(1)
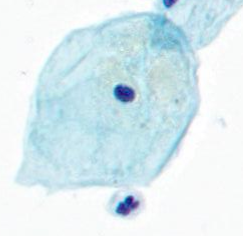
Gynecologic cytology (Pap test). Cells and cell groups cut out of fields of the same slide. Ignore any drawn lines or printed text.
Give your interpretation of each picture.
Interpretation: superficial squamous cell(s).
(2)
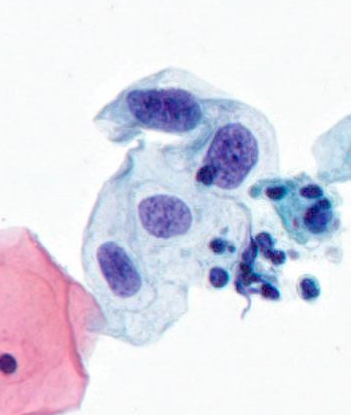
Interpretation: low-grade squamous intraepithelial lesion (LSIL).
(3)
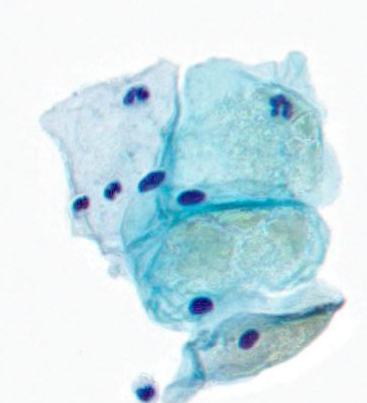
Superficial squamous cell(s). Category: normal cellular component.
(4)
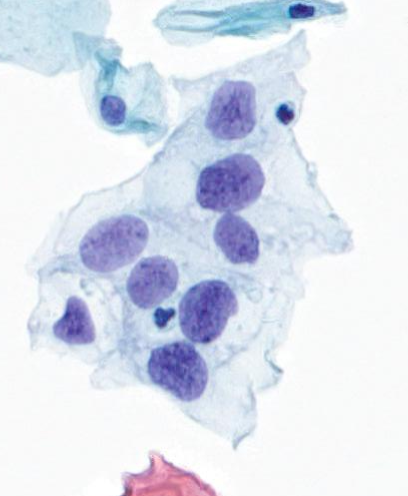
The finding here is low-grade squamous intraepithelial lesion (LSIL).
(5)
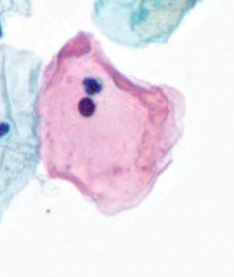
Read as superficial squamous cell(s).